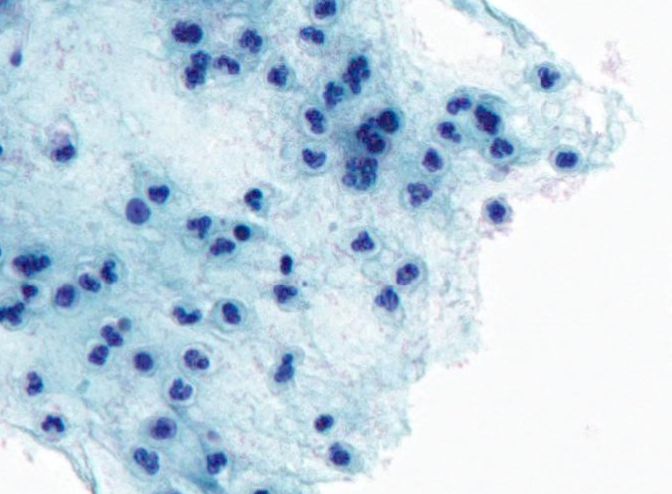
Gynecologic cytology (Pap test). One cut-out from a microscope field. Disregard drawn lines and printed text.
Read as polymorphonuclear neutrophil(s).